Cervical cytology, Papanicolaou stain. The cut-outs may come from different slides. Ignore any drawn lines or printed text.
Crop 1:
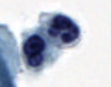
The finding here is neutrophil(s).
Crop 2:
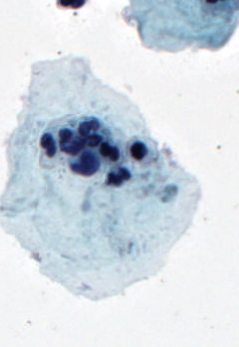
Seen here: intermediate squamous cell(s) (category: normal cellular component).
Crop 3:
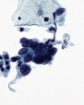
HSIL. Category: epithelial cell abnormality, squamous.
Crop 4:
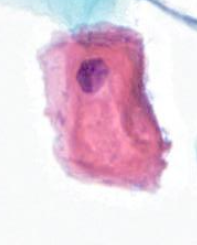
Seen here: superficial squamous cell(s) (category: normal cellular component).
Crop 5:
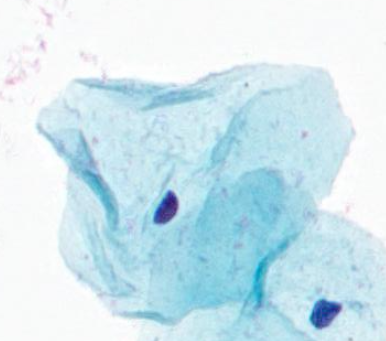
Interpretation: superficial squamous cell(s).
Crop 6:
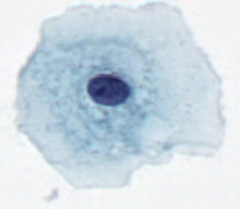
This shows intermediate squamous cell(s).
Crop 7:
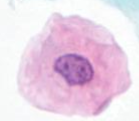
This shows keratotic change.
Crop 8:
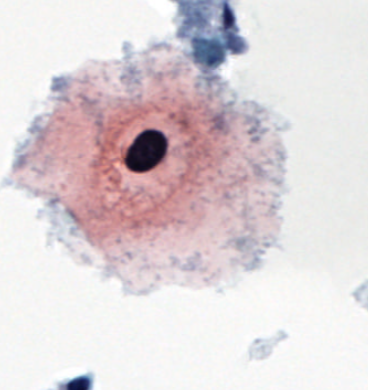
The finding here is Gardnerella vaginalis.